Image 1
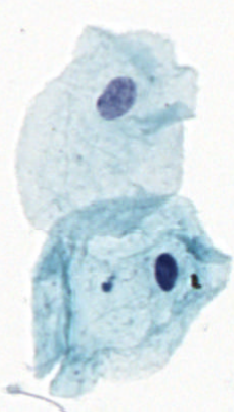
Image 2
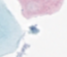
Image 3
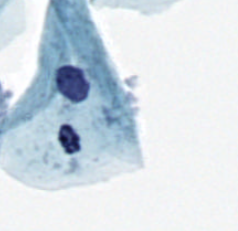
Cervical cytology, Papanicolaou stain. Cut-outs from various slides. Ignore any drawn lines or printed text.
Image 1: intermediate squamous cell(s)
Image 2: Trichomonas vaginalis
Image 3: intermediate squamous cell(s)